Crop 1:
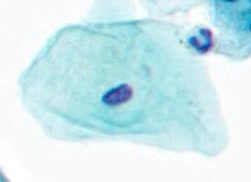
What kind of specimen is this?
Cervical cytology, Papanicolaou stain.
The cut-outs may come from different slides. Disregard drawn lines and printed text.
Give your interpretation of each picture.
Seen here: intermediate squamous cell(s) (category: normal cellular component).
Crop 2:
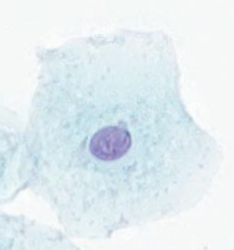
Interpretation: intermediate squamous cell(s).
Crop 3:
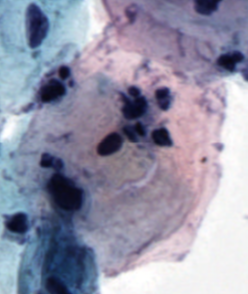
The finding here is superficial squamous cell(s).
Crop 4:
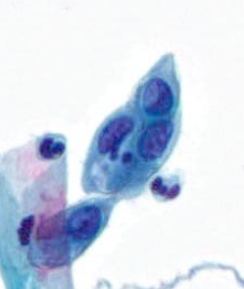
The finding here is atypical squamous cells, cannot exclude HSIL (ASC-H).
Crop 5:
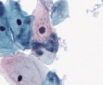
Interpretation: Trichomonas vaginalis.
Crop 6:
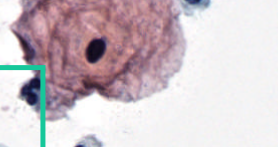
The finding here is superficial squamous cell(s).
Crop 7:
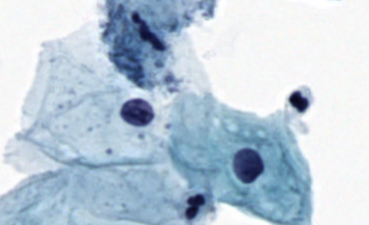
Interpretation: intermediate squamous cell(s).
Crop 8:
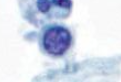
Histiocyte(s).